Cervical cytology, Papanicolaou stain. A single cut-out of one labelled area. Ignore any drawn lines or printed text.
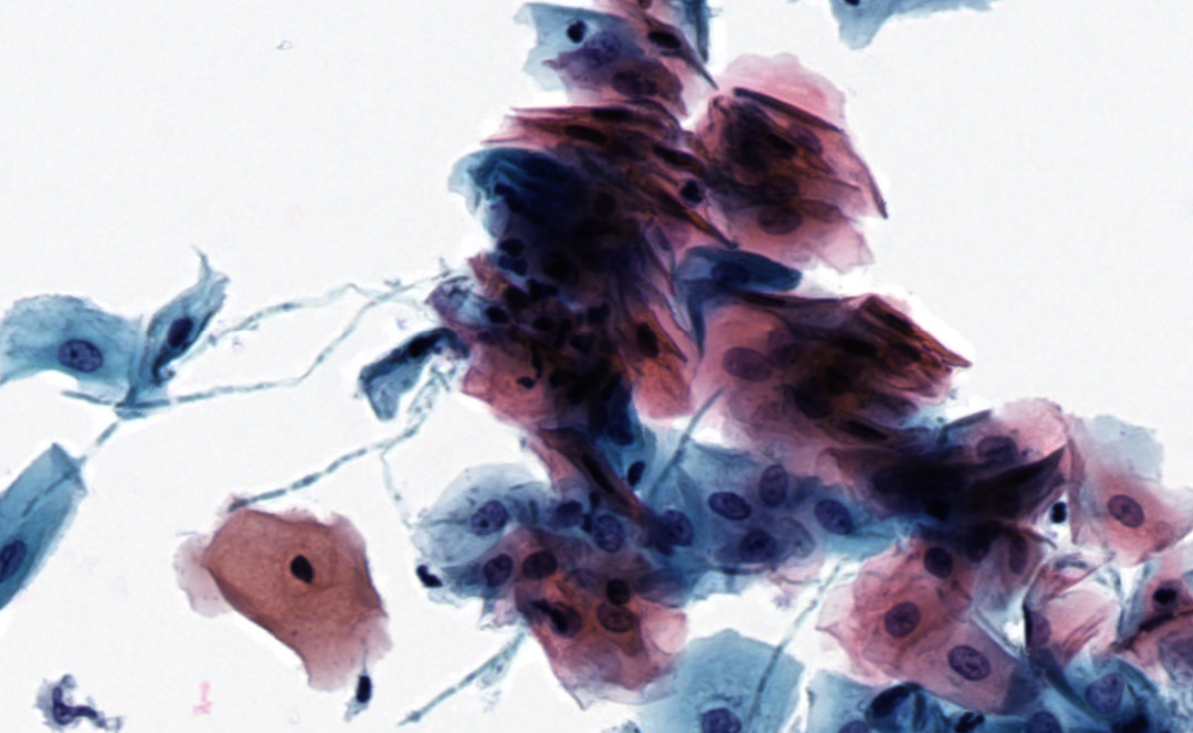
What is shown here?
Fungal organisms morphologically consistent with Candida spp.